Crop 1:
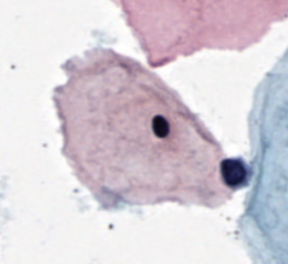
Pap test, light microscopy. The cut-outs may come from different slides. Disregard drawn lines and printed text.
{"finding": "superficial squamous cell(s)", "category": "normal cellular component"}
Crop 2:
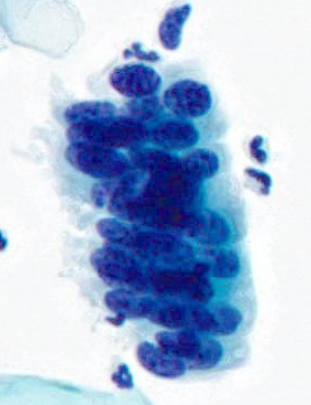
{"finding": "atypical endocervical cells, NOS", "category": "epithelial cell abnormality, glandular"}
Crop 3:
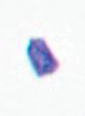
{"finding": "lymphocyte(s)"}